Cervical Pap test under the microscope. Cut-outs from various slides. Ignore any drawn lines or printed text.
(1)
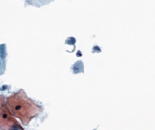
Interpretation: Trichomonas vaginalis.
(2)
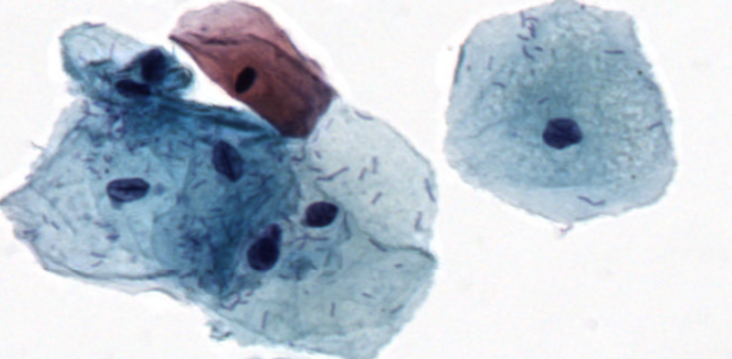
The finding here is intermediate squamous cell(s).
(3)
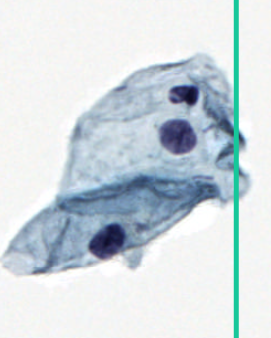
Read as intermediate squamous cell(s).